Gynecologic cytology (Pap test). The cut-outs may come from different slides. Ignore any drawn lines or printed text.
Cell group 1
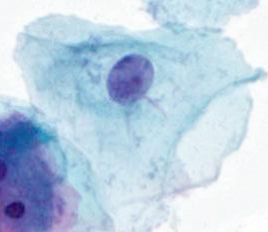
This shows intermediate squamous cell(s).
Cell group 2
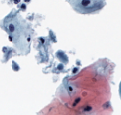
Trichomonas vaginalis. Category: organism.
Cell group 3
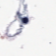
Interpretation: lymphocyte(s).
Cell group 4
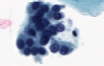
Read as squamous metaplasia.